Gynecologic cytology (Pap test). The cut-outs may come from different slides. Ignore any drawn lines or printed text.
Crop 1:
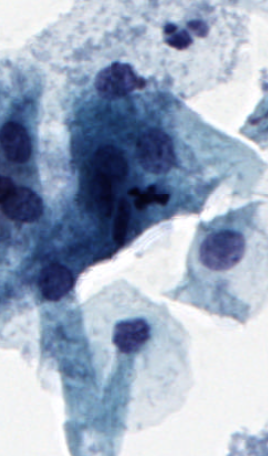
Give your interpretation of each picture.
Intermediate squamous cell(s). Category: normal cellular component.
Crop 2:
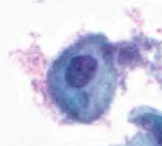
Interpretation: Gardnerella vaginalis (shift in flora suggestive of bacterial vaginosis).
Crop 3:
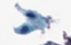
Squamous metaplasia.
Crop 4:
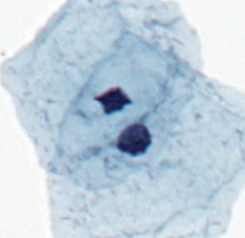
This shows intermediate squamous cell(s).
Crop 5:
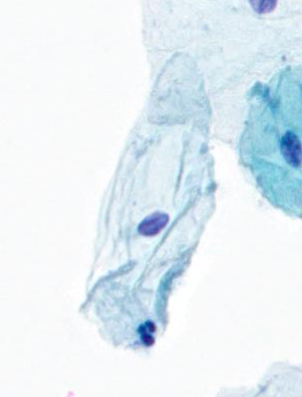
This shows intermediate squamous cell(s).
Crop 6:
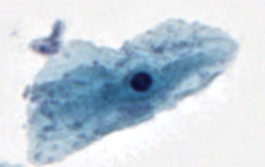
Superficial squamous cell(s). Category: normal cellular component.
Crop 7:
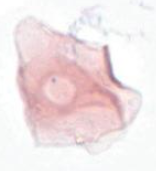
Seen here: keratotic change (category: non-neoplastic finding).
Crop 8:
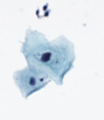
This shows intermediate squamous cell(s).